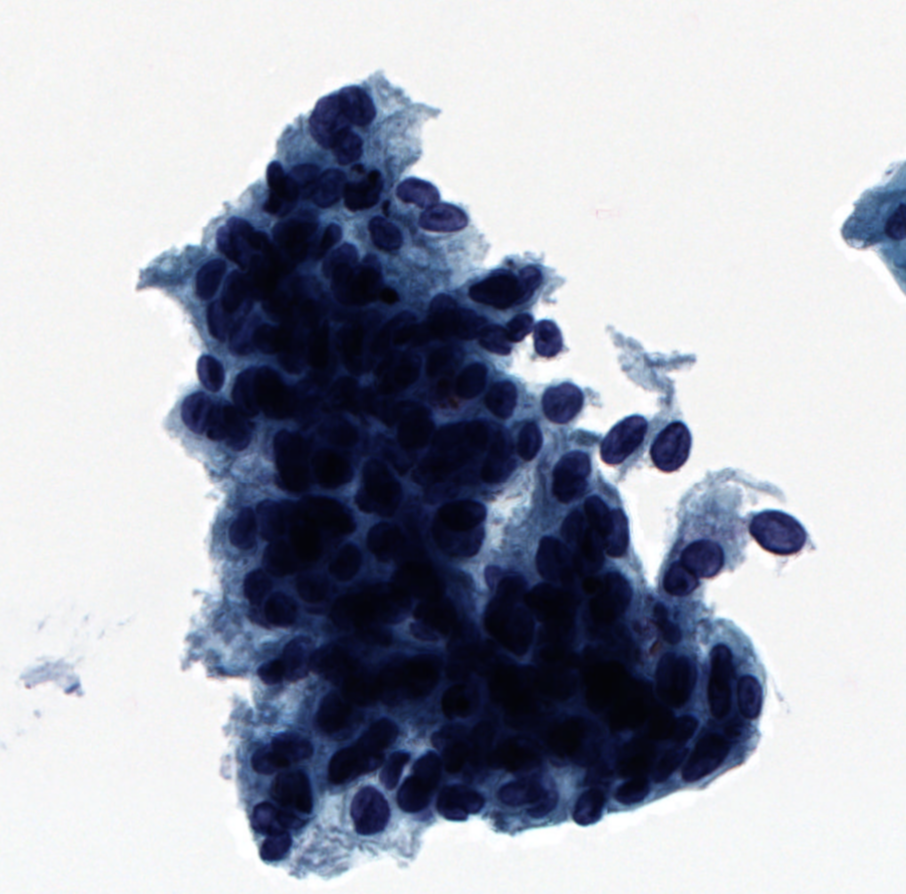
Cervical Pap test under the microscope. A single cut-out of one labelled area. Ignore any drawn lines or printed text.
The finding here is HSIL.